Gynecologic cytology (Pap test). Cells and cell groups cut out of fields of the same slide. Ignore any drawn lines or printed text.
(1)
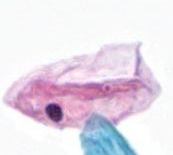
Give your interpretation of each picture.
Interpretation: superficial squamous cell(s).
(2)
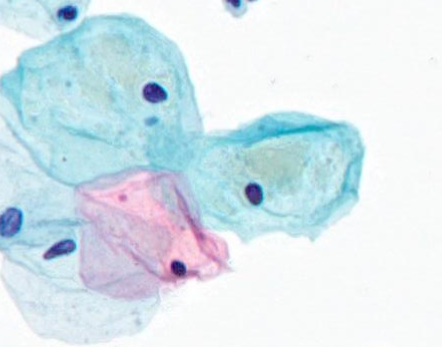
Superficial squamous cell(s).
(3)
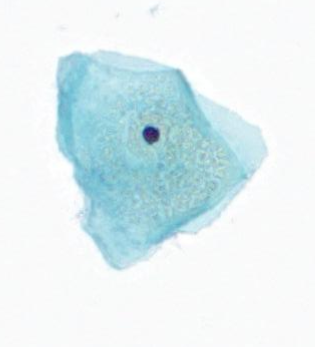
Superficial squamous cell(s). Category: normal cellular component.
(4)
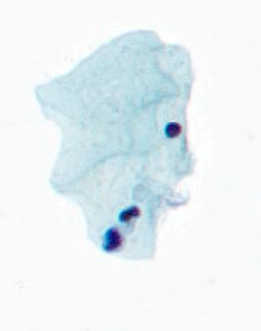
This shows superficial squamous cell(s).